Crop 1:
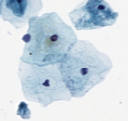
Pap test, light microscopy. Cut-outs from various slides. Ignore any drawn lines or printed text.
Read as superficial squamous cell(s).
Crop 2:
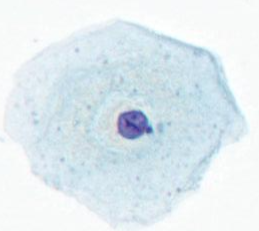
Intermediate squamous cell(s). Category: normal cellular component.
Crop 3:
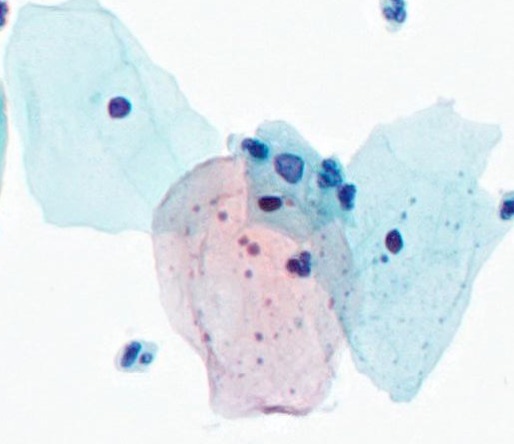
Read as superficial squamous cell(s).